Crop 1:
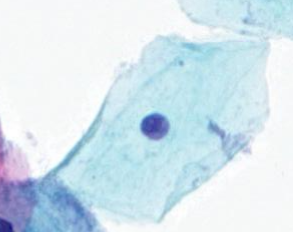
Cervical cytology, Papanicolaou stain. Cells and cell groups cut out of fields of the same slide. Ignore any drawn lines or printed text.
Finding: intermediate squamous cell(s)
Category: normal cellular component
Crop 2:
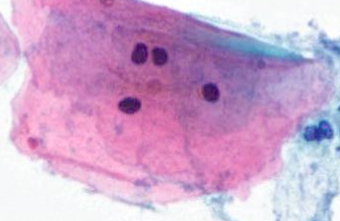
Finding: superficial squamous cell(s)
Category: normal cellular component
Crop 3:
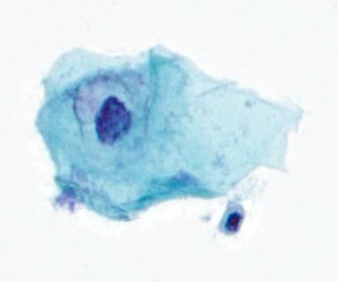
Finding: ASC-US
Category: epithelial cell abnormality, squamous